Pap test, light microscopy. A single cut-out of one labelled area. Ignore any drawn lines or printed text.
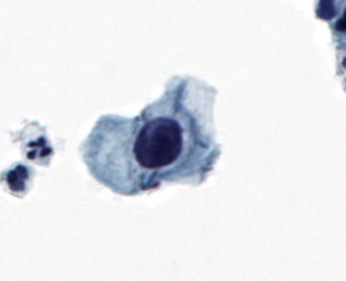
Finding: low-grade squamous intraepithelial lesion (LSIL)
Category: epithelial cell abnormality, squamous